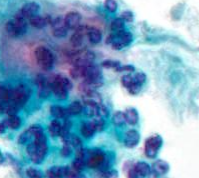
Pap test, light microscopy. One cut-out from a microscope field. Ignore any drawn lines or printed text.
The finding here is neutrophil(s).